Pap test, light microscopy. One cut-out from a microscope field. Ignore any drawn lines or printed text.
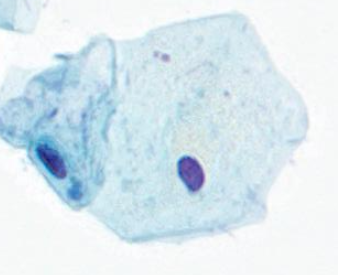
The finding here is intermediate squamous cell(s).